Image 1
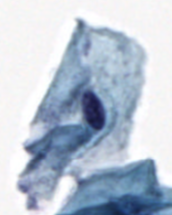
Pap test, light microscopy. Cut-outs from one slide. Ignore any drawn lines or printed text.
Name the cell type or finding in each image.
Intermediate squamous cell(s). Category: normal cellular component.
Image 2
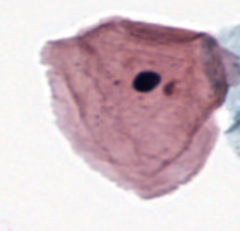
The finding here is superficial squamous cell(s).
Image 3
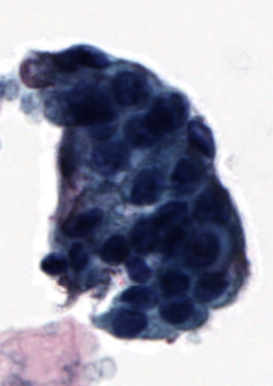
Interpretation: endocervical glandular cell(s).
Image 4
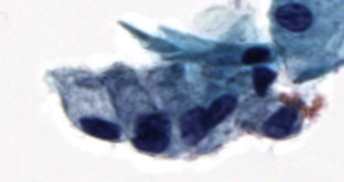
Endocervical glandular cell(s). Category: normal cellular component.
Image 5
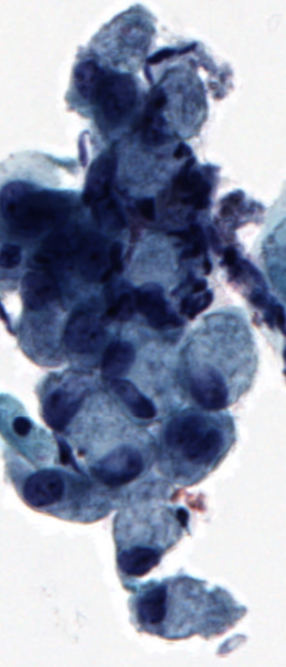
Interpretation: endocervical glandular cell(s).
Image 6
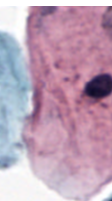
The finding here is superficial squamous cell(s).